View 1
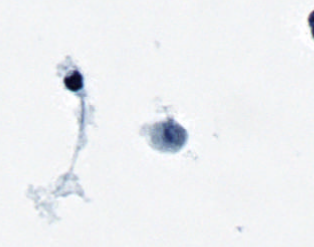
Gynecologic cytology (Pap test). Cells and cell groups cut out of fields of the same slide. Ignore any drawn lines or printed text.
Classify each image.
This shows Trichomonas vaginalis.
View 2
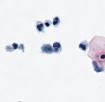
Seen here: Trichomonas vaginalis (category: organism).
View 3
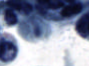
The finding here is Trichomonas vaginalis.
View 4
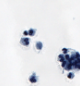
Trichomonas vaginalis. Category: organism.
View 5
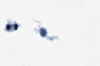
This shows Trichomonas vaginalis.